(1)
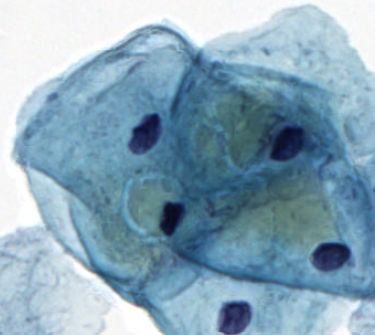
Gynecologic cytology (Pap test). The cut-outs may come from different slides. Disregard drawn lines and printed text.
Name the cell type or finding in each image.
Intermediate squamous cell(s). Category: normal cellular component.
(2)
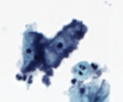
Seen here: Gardnerella vaginalis (shift in flora suggestive of bacterial vaginosis) (category: organism).
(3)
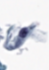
This shows endocervical glandular cell(s).
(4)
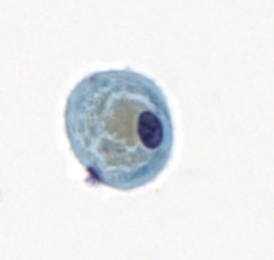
The finding here is parabasal cell(s).
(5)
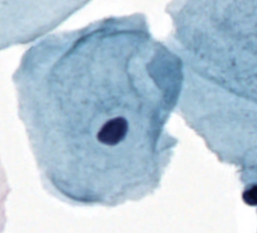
Seen here: intermediate squamous cell(s) (category: normal cellular component).